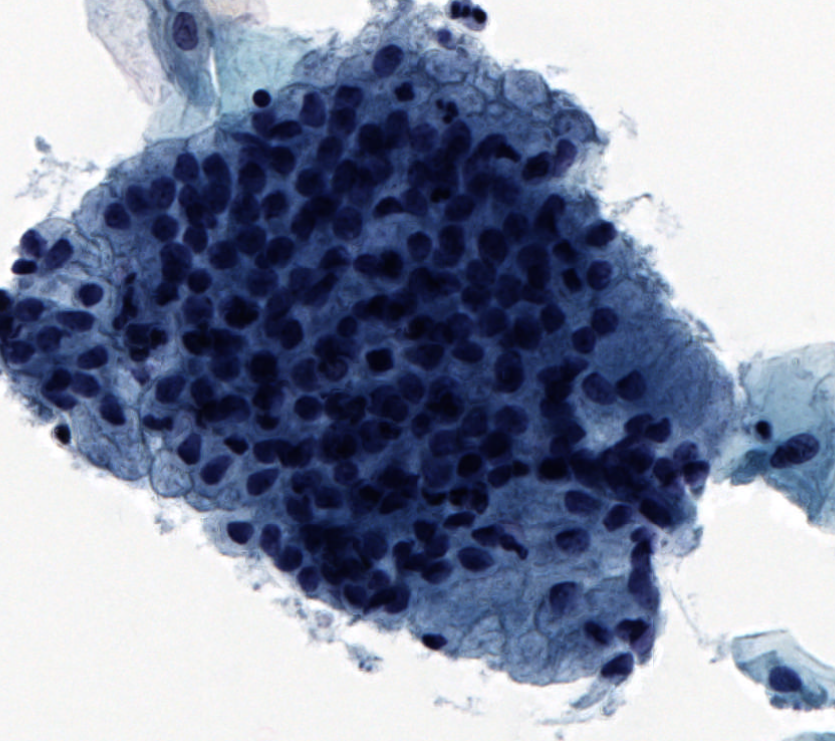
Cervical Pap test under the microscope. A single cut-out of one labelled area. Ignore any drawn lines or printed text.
Read as high-grade squamous intraepithelial lesion (HSIL).